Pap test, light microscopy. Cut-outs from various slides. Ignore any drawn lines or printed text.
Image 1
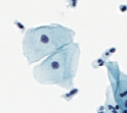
Intermediate squamous cell(s).
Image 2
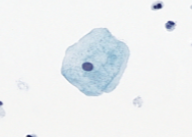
Intermediate squamous cell(s).
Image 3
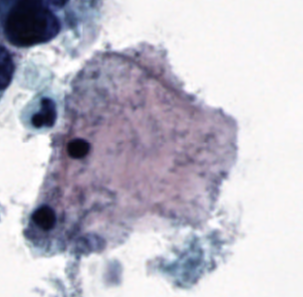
The finding here is superficial squamous cell(s).
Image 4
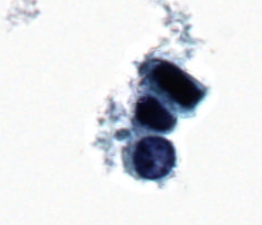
The finding here is atypical glandular cells, favor neoplastic.
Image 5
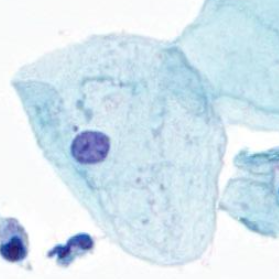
The finding here is intermediate squamous cell(s).